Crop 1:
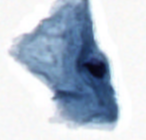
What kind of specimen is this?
Pap test, light microscopy.
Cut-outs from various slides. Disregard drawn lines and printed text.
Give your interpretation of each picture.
Superficial squamous cell(s).
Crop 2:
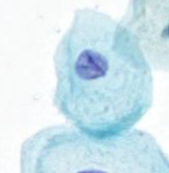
The finding here is intermediate squamous cell(s).
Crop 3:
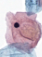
Interpretation: superficial squamous cell(s).
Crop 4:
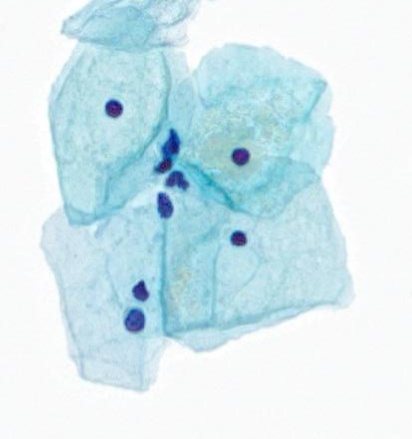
Superficial squamous cell(s).
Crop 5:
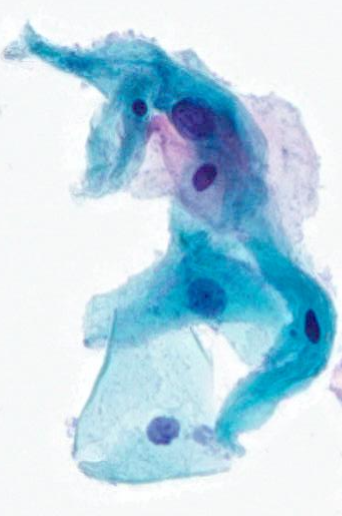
Seen here: intermediate squamous cell(s) (category: normal cellular component).